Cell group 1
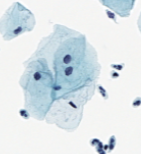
Gynecologic cytology (Pap test).
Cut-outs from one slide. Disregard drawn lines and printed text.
Intermediate squamous cell(s).
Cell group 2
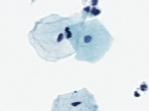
Intermediate squamous cell(s). Category: normal cellular component.